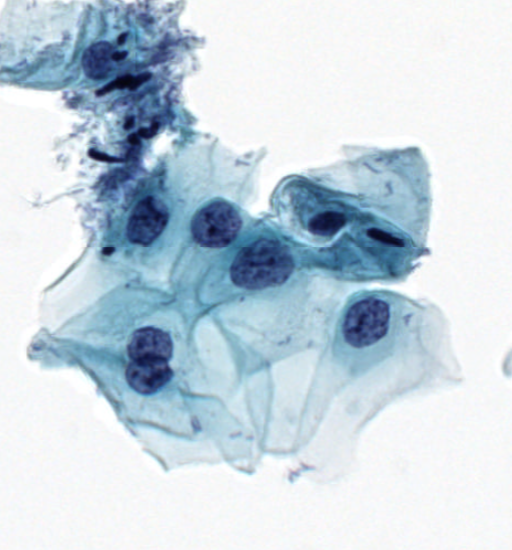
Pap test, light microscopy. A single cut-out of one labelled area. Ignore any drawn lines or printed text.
Interpretation: low-grade squamous intraepithelial lesion (LSIL).